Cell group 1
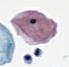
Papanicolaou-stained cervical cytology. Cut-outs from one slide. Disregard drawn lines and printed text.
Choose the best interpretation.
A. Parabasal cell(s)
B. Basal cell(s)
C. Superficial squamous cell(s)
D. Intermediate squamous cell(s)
C. Superficial squamous cell(s)
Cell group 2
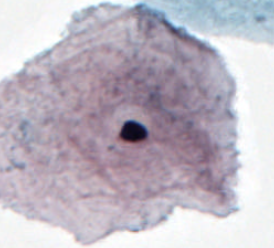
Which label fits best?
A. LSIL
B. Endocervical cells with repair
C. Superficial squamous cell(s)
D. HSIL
C. Superficial squamous cell(s)
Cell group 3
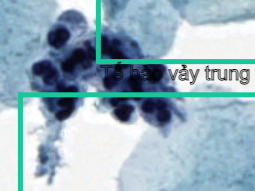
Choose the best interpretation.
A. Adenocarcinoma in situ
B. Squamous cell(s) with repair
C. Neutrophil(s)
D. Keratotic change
C. Neutrophil(s)